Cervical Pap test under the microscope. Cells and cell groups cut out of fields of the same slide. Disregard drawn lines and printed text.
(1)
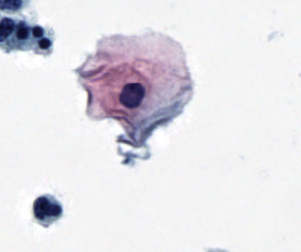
{"finding": "superficial squamous cell(s)", "category": "normal cellular component"}
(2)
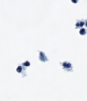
{"finding": "Trichomonas vaginalis", "category": "organism"}
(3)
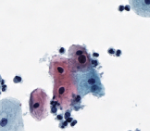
{"finding": "squamous cell(s) with a perinuclear halo"}
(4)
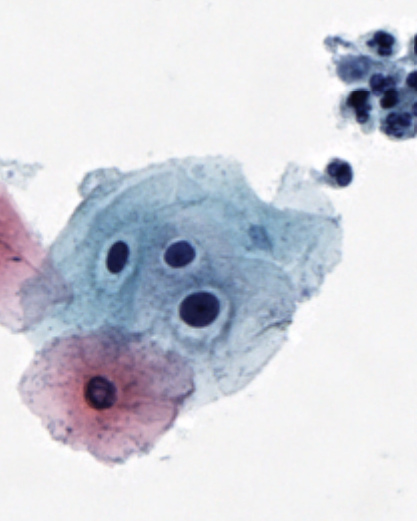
{"finding": "squamous cell(s) with a perinuclear halo"}
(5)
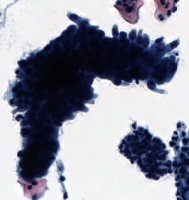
{"finding": "endocervical cell(s)", "category": "normal cellular component"}
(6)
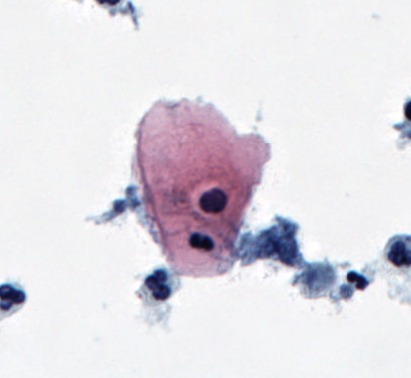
{"finding": "squamous cell(s) with a perinuclear halo"}